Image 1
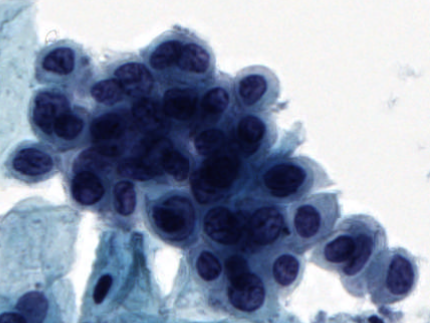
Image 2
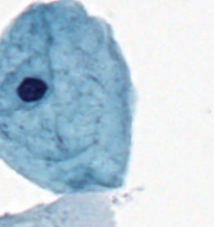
Gynecologic cytology (Pap test).
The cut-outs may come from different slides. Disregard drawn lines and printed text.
Image 1: HSIL
Image 2: intermediate squamous cell(s)